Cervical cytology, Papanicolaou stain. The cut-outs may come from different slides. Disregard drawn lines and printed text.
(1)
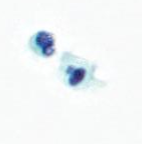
The finding here is polymorphonuclear neutrophil(s).
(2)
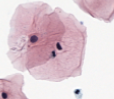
Read as superficial squamous cell(s).
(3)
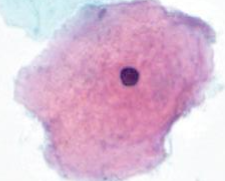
Superficial squamous cell(s).
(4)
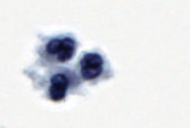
Polymorphonuclear neutrophil(s).
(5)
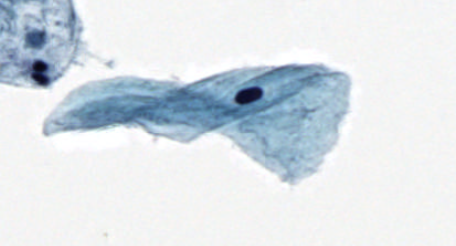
Intermediate squamous cell(s).
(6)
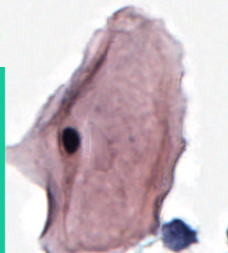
Interpretation: superficial squamous cell(s).